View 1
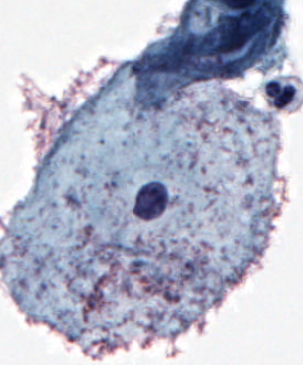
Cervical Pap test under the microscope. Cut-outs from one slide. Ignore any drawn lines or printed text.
{"finding": "Gardnerella vaginalis", "category": "organism"}
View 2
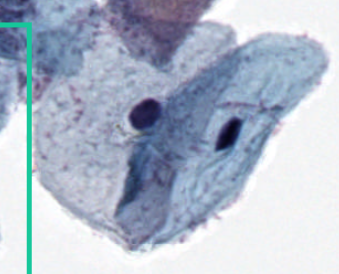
{"finding": "superficial squamous cell(s)", "category": "normal cellular component"}
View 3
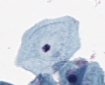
{"finding": "intermediate squamous cell(s)", "category": "normal cellular component"}